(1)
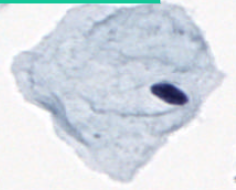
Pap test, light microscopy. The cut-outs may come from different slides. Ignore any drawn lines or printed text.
{"finding": "superficial squamous cell(s)", "category": "normal cellular component"}
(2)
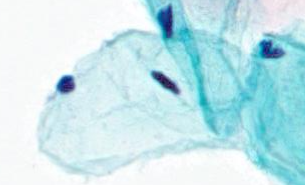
{"finding": "superficial squamous cell(s)", "category": "normal cellular component"}
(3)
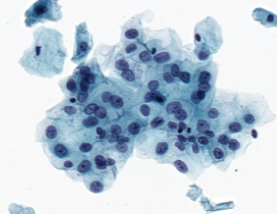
{"finding": "LSIL", "category": "epithelial cell abnormality, squamous"}
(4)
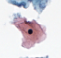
{"finding": "superficial squamous cell(s)", "category": "normal cellular component"}
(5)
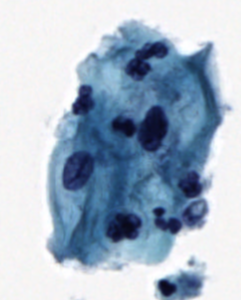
{"finding": "ASC-US", "category": "epithelial cell abnormality, squamous"}
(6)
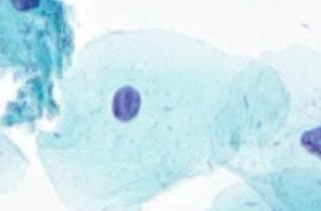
{"finding": "superficial squamous cell(s)", "category": "normal cellular component"}